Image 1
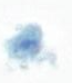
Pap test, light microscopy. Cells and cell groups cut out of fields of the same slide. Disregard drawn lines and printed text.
This shows Trichomonas vaginalis.
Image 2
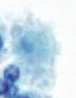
Read as Trichomonas vaginalis.
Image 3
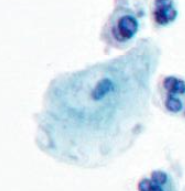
Superficial squamous cell(s). Category: normal cellular component.